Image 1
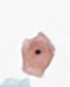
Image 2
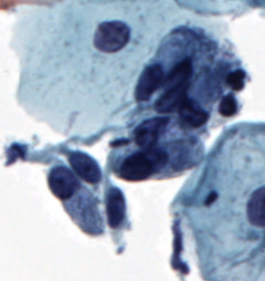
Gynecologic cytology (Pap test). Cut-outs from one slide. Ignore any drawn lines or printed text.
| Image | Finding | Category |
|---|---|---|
| 1 | superficial squamous cell(s) | normal cellular component |
| 2 | endocervical glandular cell(s) | normal cellular component |